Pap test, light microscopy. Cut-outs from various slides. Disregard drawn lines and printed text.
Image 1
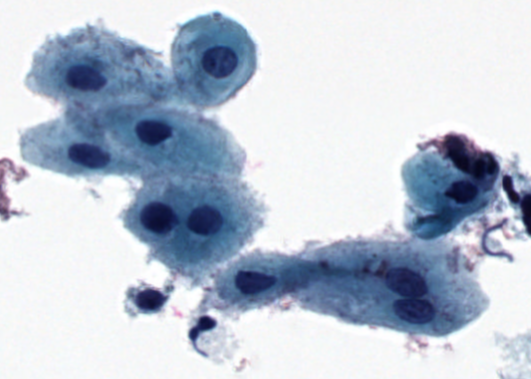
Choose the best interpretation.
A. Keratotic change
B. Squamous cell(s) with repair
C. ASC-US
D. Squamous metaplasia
D. Squamous metaplasia
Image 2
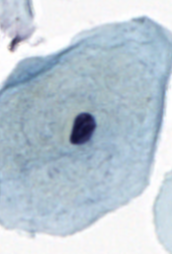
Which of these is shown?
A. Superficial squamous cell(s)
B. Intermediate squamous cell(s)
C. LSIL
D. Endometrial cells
A. Superficial squamous cell(s)